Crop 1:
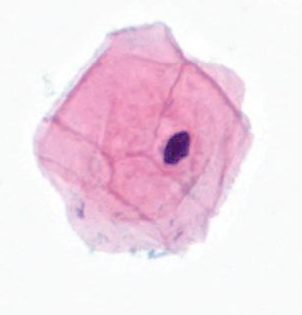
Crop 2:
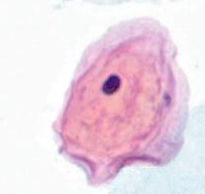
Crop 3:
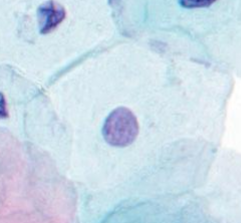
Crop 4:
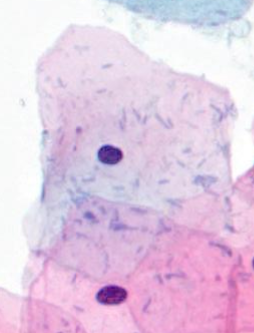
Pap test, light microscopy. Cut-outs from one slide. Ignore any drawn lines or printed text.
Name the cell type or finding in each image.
Crop 1: superficial squamous cell(s)
Crop 2: superficial squamous cell(s)
Crop 3: intermediate squamous cell(s)
Crop 4: superficial squamous cell(s)